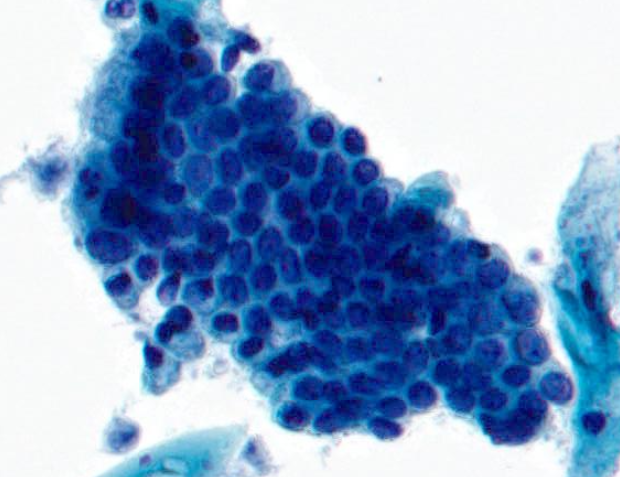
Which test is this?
Gynecologic cytology (Pap test).
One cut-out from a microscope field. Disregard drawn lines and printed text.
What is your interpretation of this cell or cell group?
The finding here is endocervical cell(s).